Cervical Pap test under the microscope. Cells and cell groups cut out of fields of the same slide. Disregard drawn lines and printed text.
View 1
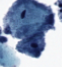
Finding: shift in flora suggestive of bacterial vaginosis
Category: organism
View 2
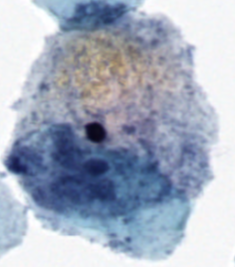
Finding: superficial squamous cell(s)
Category: normal cellular component
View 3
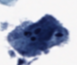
Finding: shift in flora suggestive of bacterial vaginosis
Category: organism
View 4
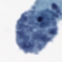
Finding: shift in flora suggestive of bacterial vaginosis
Category: organism
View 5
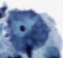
Finding: shift in flora suggestive of bacterial vaginosis
Category: organism
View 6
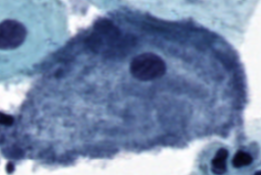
Finding: shift in flora suggestive of bacterial vaginosis
Category: organism
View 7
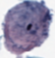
Finding: shift in flora suggestive of bacterial vaginosis
Category: organism
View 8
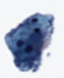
Finding: shift in flora suggestive of bacterial vaginosis
Category: organism